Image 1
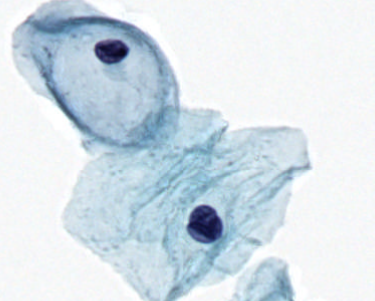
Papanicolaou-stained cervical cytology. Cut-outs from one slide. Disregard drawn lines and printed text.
Finding: intermediate squamous cell(s)
Category: normal cellular component
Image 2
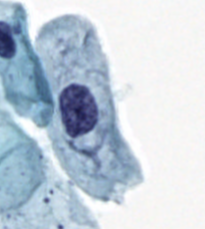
Finding: ASC-US
Category: epithelial cell abnormality, squamous
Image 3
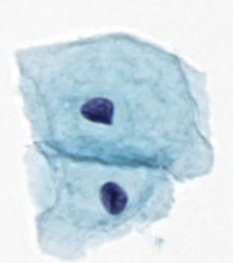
Finding: intermediate squamous cell(s)
Category: normal cellular component